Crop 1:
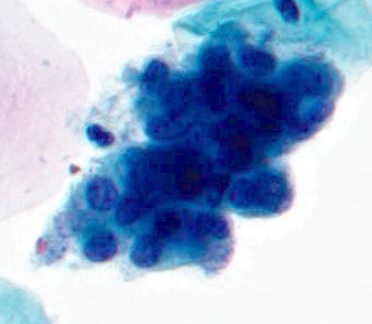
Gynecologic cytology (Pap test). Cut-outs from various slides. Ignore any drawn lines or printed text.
This shows squamous metaplasia.
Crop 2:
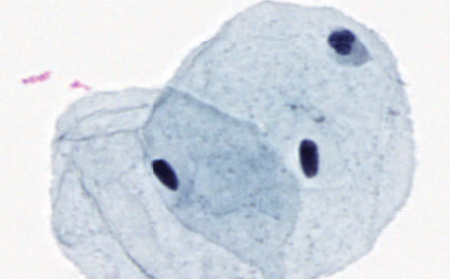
The finding here is superficial squamous cell(s).
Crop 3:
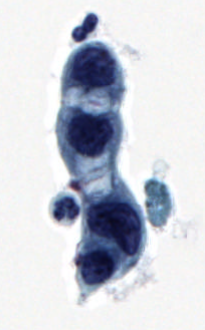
Read as HSIL.
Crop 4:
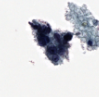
Interpretation: HSIL.
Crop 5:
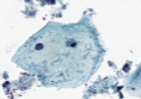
Intermediate squamous cell(s). Category: normal cellular component.
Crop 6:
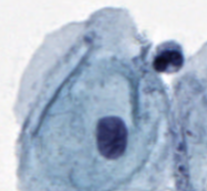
Interpretation: intermediate squamous cell(s).